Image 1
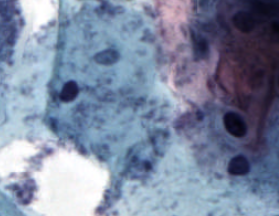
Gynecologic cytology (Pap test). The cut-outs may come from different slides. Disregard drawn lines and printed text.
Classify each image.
Gardnerella vaginalis (shift in flora suggestive of bacterial vaginosis).
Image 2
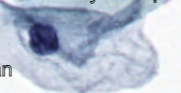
Intermediate squamous cell(s).
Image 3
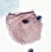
Superficial squamous cell(s). Category: normal cellular component.